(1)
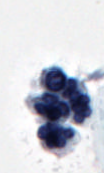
Pap test, light microscopy.
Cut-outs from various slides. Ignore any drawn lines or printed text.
The finding here is neutrophil(s).
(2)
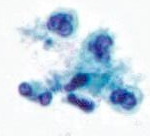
The finding here is neutrophil(s).
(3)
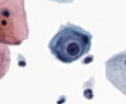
Seen here: atypical squamous cells of undetermined significance (ASC-US) (category: epithelial cell abnormality, squamous).
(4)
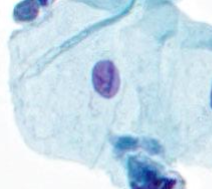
The finding here is intermediate squamous cell(s).
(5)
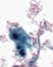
The finding here is squamous metaplasia.